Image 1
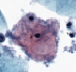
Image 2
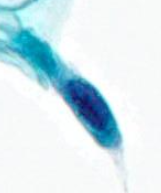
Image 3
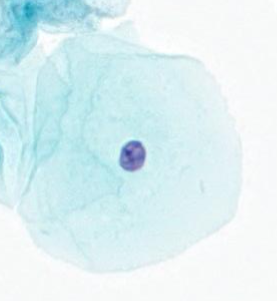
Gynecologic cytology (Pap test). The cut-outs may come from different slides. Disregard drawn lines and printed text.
{"image_1": "Gardnerella vaginalis", "image_2": "tubal metaplasia", "image_3": "intermediate squamous cell(s)"}